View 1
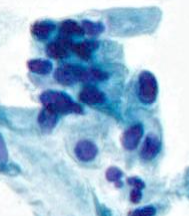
Cervical cytology, Papanicolaou stain.
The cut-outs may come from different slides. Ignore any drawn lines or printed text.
Finding: atypical glandular cells, favor neoplastic (AGC-FN)
Category: epithelial cell abnormality, glandular
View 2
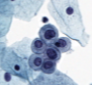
Finding: ASC-H
Category: epithelial cell abnormality, squamous
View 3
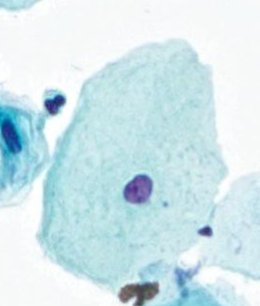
Finding: superficial squamous cell(s)
Category: normal cellular component
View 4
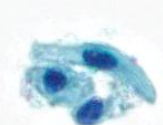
Finding: squamous metaplasia
Category: non-neoplastic finding
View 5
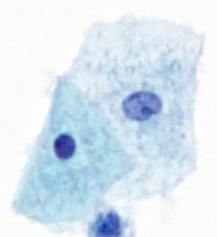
Finding: intermediate squamous cell(s)
Category: normal cellular component